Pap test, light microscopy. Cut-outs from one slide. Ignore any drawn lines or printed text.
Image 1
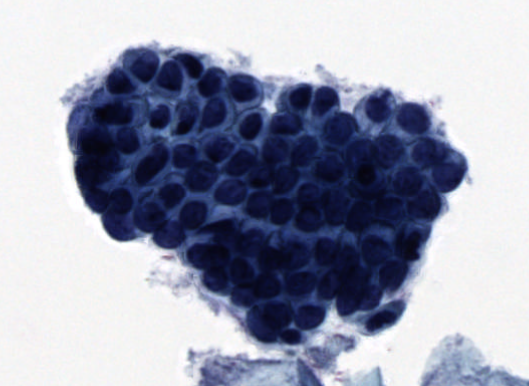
Finding: endocervical glandular cell(s)
Category: normal cellular component
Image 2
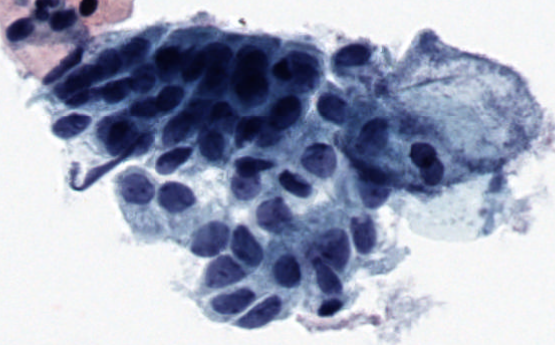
Finding: endocervical glandular cell(s)
Category: normal cellular component
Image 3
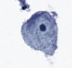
Finding: shift in flora suggestive of bacterial vaginosis
Category: organism
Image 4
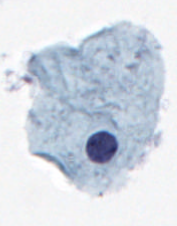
Finding: intermediate squamous cell(s)
Category: normal cellular component
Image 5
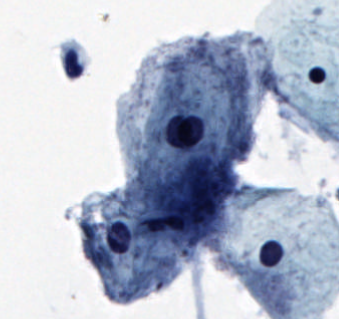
Finding: shift in flora suggestive of bacterial vaginosis
Category: organism
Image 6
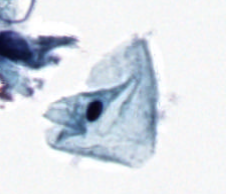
Finding: superficial squamous cell(s)
Category: normal cellular component
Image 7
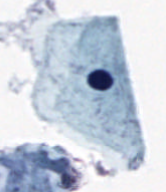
Finding: intermediate squamous cell(s)
Category: normal cellular component
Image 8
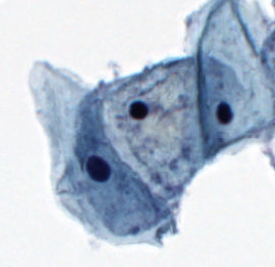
Finding: shift in flora suggestive of bacterial vaginosis
Category: organism